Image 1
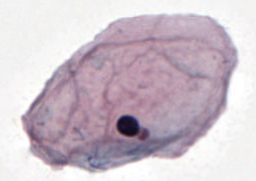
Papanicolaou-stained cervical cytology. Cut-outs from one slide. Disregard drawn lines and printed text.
Interpretation: superficial squamous cell(s).
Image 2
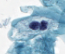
The finding here is low-grade squamous intraepithelial lesion (LSIL).
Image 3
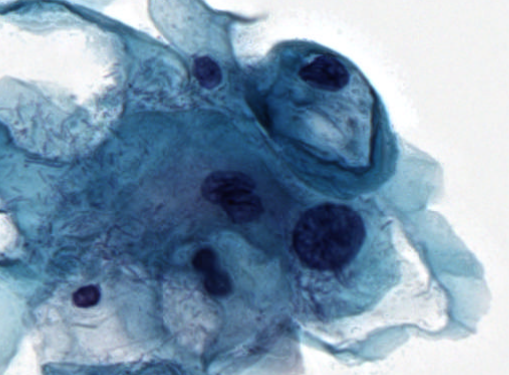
Read as low-grade squamous intraepithelial lesion (LSIL).
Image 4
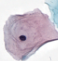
Interpretation: superficial squamous cell(s).